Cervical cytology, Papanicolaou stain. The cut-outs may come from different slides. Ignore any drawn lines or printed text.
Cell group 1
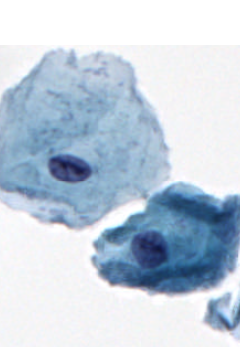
Read as intermediate squamous cell(s).
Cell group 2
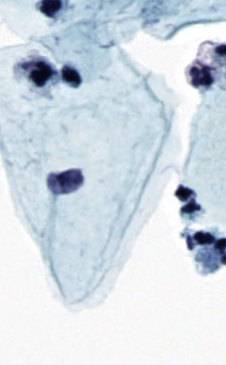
This shows intermediate squamous cell(s).
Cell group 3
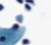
The finding here is Trichomonas vaginalis.
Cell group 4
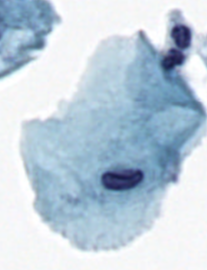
Seen here: superficial squamous cell(s) (category: normal cellular component).
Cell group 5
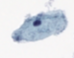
The finding here is intermediate squamous cell(s).
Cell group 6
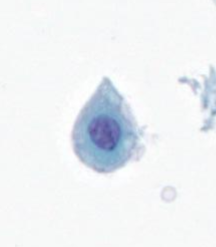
The finding here is squamous metaplasia.
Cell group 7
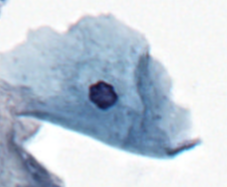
This shows superficial squamous cell(s).
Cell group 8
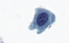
Squamous metaplasia. Category: non-neoplastic finding.